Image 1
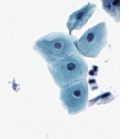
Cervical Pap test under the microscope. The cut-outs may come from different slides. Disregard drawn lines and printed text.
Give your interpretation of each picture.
Squamous cell(s) with repair. Category: non-neoplastic finding.
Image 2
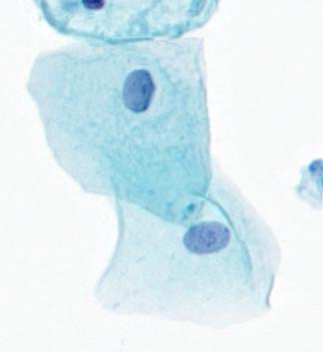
Intermediate squamous cell(s).
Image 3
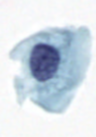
This shows atypical squamous cells of undetermined significance (ASC-US).